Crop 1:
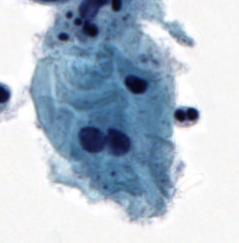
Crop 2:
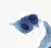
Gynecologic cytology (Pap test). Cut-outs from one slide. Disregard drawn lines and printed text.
{"crop_1": "intermediate squamous cell(s)", "crop_2": "LSIL"}